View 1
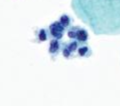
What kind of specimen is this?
Cervical cytology, Papanicolaou stain.
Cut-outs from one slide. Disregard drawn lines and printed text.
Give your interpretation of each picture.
This shows polymorphonuclear neutrophil(s).
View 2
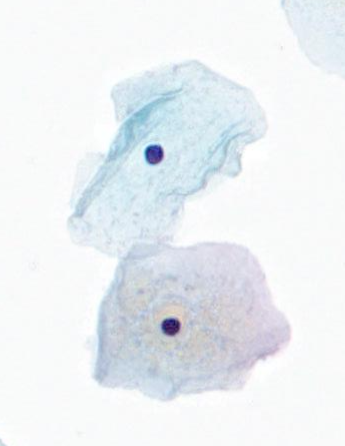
The finding here is superficial squamous cell(s).
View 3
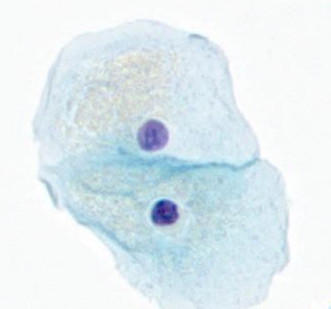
This shows intermediate squamous cell(s).
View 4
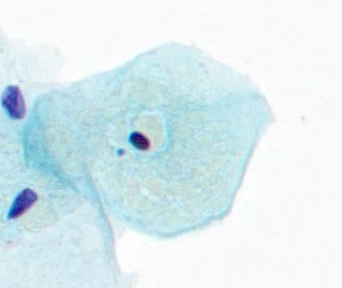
Interpretation: superficial squamous cell(s).
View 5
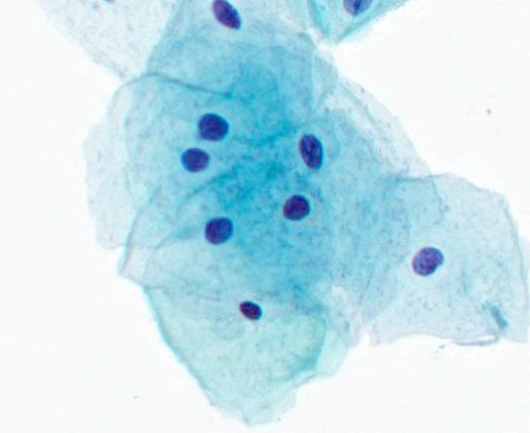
Interpretation: intermediate squamous cell(s).
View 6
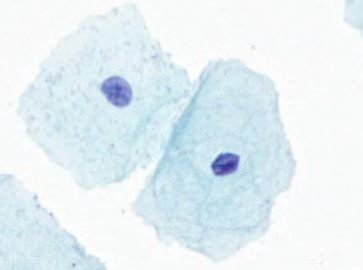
Interpretation: intermediate squamous cell(s).